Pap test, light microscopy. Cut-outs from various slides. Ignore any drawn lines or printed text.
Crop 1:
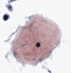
Superficial squamous cell(s). Category: normal cellular component.
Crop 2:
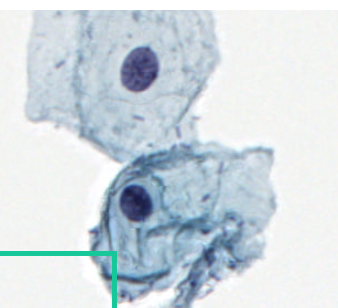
Intermediate squamous cell(s). Category: normal cellular component.
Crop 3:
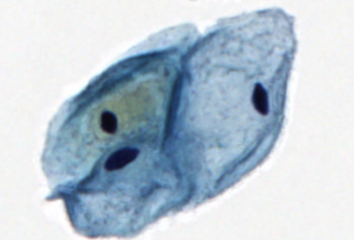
Superficial squamous cell(s). Category: normal cellular component.
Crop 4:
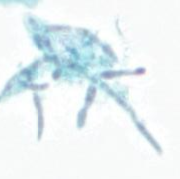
Fungal organisms morphologically consistent with Candida spp.